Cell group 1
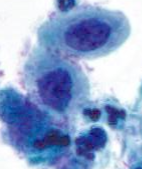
Papanicolaou-stained cervical cytology.
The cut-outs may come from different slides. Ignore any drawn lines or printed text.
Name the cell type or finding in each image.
This shows atypical squamous cells, cannot exclude HSIL (ASC-H).
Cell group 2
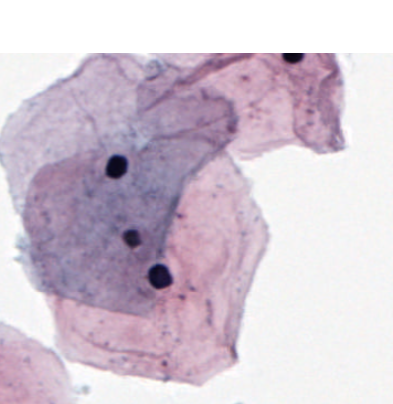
Superficial squamous cell(s). Category: normal cellular component.
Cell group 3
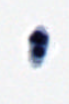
This shows neutrophil(s).
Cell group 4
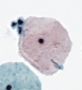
Read as superficial squamous cell(s).